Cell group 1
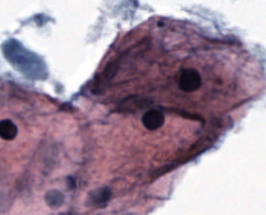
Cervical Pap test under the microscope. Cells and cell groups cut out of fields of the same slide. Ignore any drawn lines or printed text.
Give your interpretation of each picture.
This shows superficial squamous cell(s).
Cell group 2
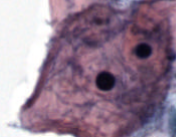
Interpretation: superficial squamous cell(s).
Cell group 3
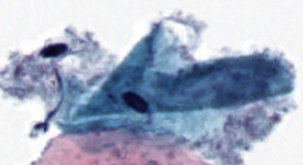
This shows intermediate squamous cell(s).
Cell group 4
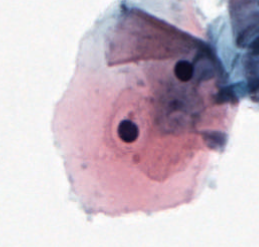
Seen here: superficial squamous cell(s) (category: normal cellular component).